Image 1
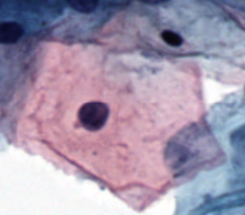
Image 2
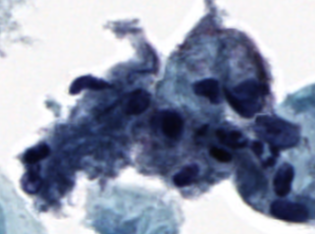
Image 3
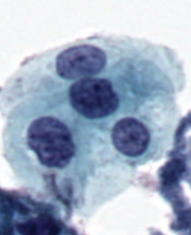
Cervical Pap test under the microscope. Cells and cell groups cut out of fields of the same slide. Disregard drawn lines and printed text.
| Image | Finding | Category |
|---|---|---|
| 1 | superficial squamous cell(s) | normal cellular component |
| 2 | endocervical cell(s) | normal cellular component |
| 3 | squamous metaplasia | non-neoplastic finding |